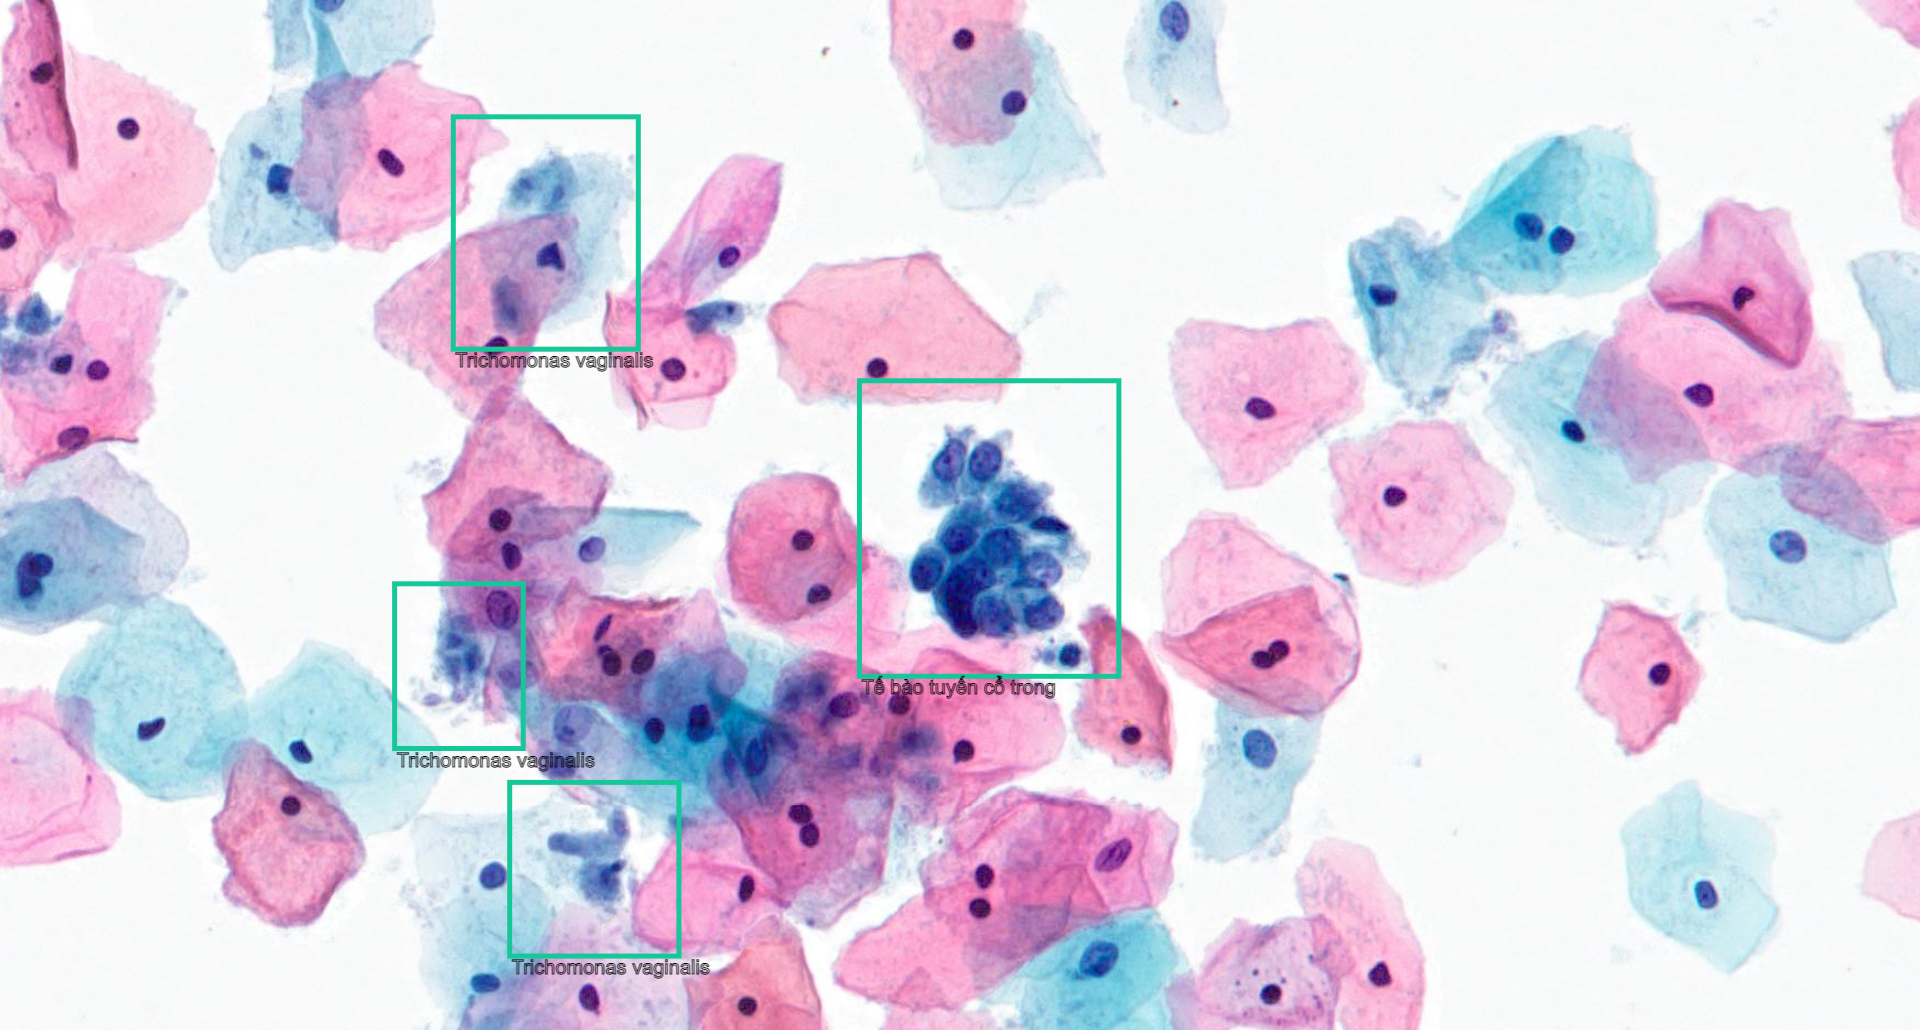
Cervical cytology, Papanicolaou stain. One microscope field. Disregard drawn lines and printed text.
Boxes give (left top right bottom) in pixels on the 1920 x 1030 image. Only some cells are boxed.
Trichomonas vaginalis at (0 257 108 415)
Trichomonas vaginalis at (395 584 523 749)
Trichomonas vaginalis at (453 117 638 349)
Trichomonas vaginalis at (510 782 679 956)
Trichomonas vaginalis at (661 239 778 390)
Endocervical glandular cell(s) at (859 381 1119 676)
Superficial squamous cell(s) at (1144 268 1372 509)
Superficial squamous cell(s) at (1536 570 1739 767)